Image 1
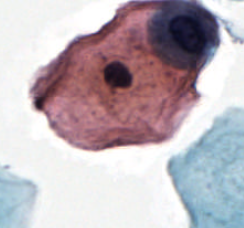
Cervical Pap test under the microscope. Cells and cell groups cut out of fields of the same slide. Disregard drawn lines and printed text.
Superficial squamous cell(s).
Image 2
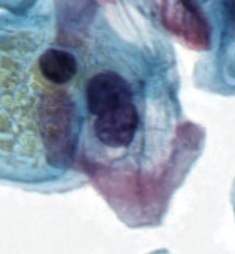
Read as low-grade squamous intraepithelial lesion (LSIL).
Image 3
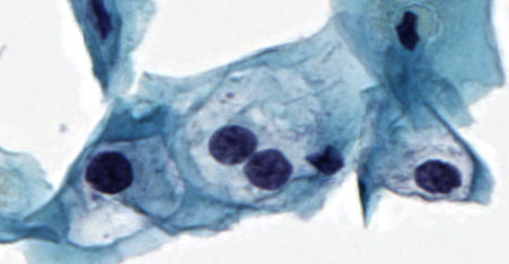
Low-grade squamous intraepithelial lesion (LSIL). Category: epithelial cell abnormality, squamous.